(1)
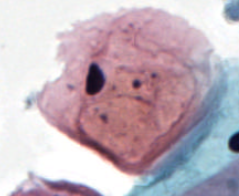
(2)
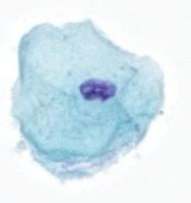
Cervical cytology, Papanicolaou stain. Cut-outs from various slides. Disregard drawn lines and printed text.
Image 1: superficial squamous cell(s)
Image 2: intermediate squamous cell(s)